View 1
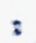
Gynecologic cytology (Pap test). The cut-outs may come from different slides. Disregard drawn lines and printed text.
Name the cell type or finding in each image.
This shows neutrophil(s).
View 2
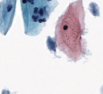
Interpretation: Trichomonas vaginalis.
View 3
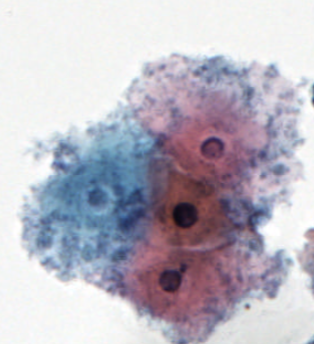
Gardnerella vaginalis (shift in flora suggestive of bacterial vaginosis).